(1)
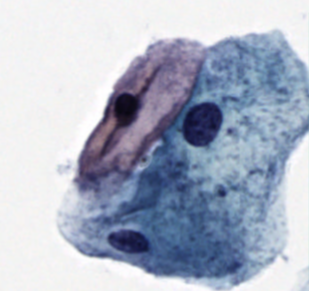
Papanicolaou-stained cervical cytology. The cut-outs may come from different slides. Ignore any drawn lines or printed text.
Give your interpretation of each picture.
Superficial squamous cell(s).
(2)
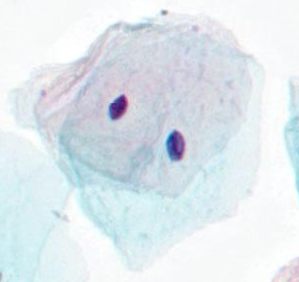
The finding here is superficial squamous cell(s).
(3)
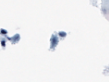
Trichomonas vaginalis. Category: organism.
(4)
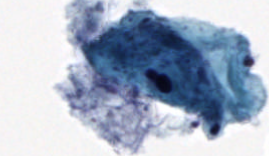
This shows intermediate squamous cell(s).
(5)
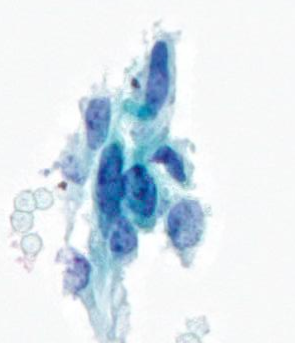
Atypical squamous cells, cannot exclude HSIL (ASC-H).
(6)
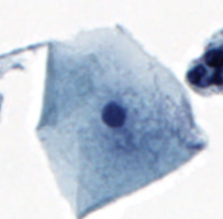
Superficial squamous cell(s).